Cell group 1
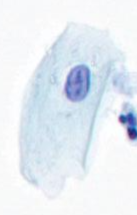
Cervical Pap test under the microscope.
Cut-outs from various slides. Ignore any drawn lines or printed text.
The finding here is intermediate squamous cell(s).
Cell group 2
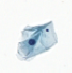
Intermediate squamous cell(s).
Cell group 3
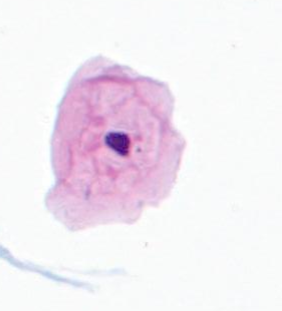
Superficial squamous cell(s). Category: normal cellular component.
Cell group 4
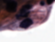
Low-grade squamous intraepithelial lesion (LSIL).
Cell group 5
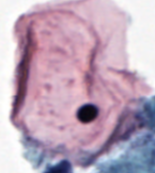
Superficial squamous cell(s). Category: normal cellular component.